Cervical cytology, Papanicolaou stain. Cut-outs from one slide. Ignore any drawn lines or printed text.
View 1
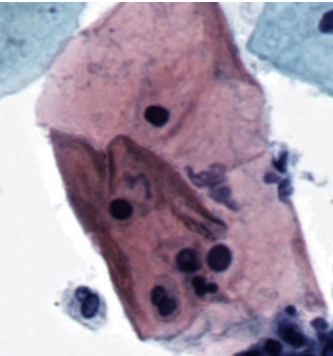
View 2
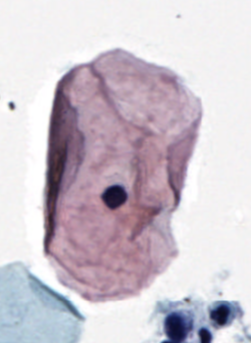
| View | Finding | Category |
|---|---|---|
| 1 | superficial squamous cell(s) | normal cellular component |
| 2 | superficial squamous cell(s) | normal cellular component |